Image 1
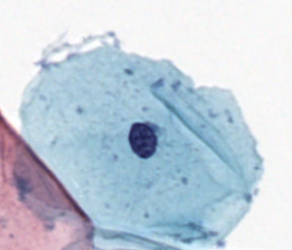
Papanicolaou-stained cervical cytology.
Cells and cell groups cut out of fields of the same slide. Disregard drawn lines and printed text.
Finding: intermediate squamous cell(s)
Category: normal cellular component
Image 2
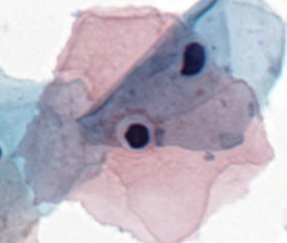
Finding: superficial squamous cell(s)
Category: normal cellular component